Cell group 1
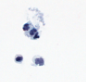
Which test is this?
Pap test, light microscopy.
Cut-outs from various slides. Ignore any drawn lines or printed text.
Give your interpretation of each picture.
Read as polymorphonuclear neutrophil(s).
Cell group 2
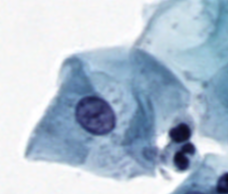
Intermediate squamous cell(s). Category: normal cellular component.
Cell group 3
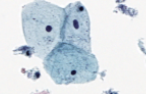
The finding here is intermediate squamous cell(s).